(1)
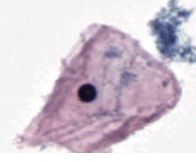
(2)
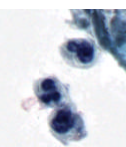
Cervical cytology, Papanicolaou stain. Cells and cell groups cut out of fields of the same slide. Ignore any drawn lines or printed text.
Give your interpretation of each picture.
Image 1: superficial squamous cell(s)
Image 2: neutrophil(s)